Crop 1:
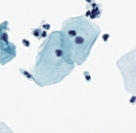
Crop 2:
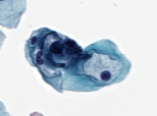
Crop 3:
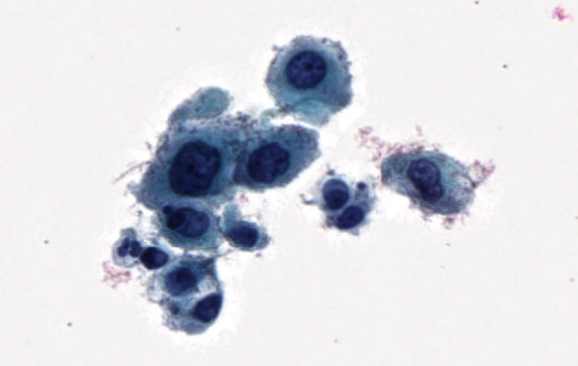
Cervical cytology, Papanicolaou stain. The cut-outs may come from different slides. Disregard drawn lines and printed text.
{"crop_1": "intermediate squamous cell(s)", "crop_2": "LSIL", "crop_3": "squamous cell carcinoma"}